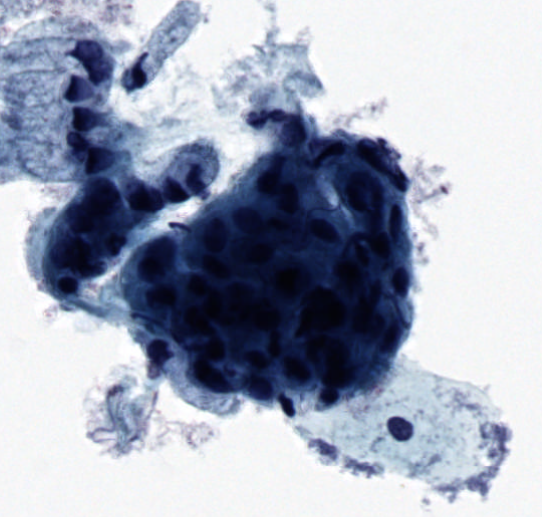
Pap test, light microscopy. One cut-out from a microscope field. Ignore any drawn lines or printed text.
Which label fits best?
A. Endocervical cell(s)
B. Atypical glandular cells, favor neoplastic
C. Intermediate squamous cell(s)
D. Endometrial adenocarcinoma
A. Endocervical cell(s)